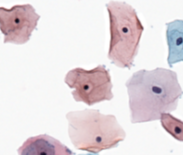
Gynecologic cytology (Pap test).
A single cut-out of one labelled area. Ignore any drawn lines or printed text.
Superficial squamous cell(s).